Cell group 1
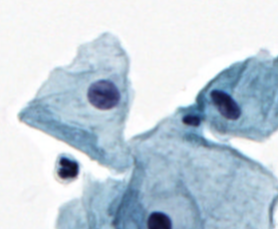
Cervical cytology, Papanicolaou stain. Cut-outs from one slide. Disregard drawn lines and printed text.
The finding here is intermediate squamous cell(s).
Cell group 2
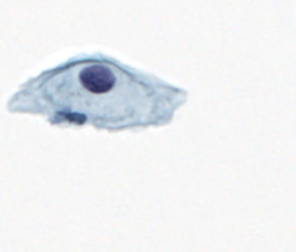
Parabasal cell(s).
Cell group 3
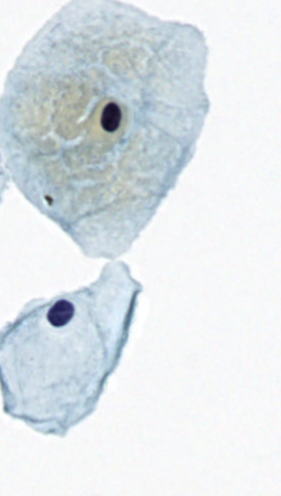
Interpretation: superficial squamous cell(s).
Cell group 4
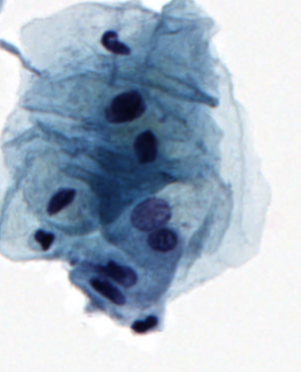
Seen here: ASC-US (category: epithelial cell abnormality, squamous).
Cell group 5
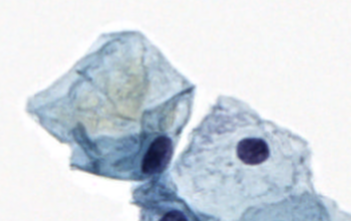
The finding here is intermediate squamous cell(s).
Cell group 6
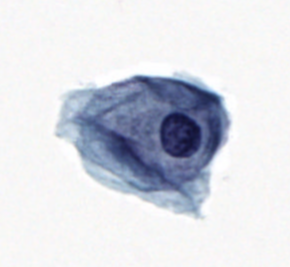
ASC-US.